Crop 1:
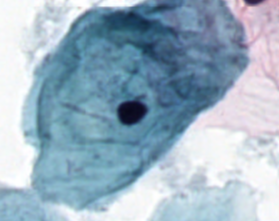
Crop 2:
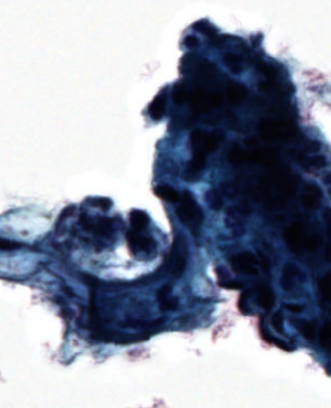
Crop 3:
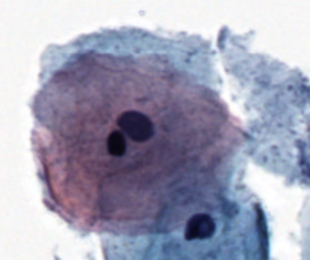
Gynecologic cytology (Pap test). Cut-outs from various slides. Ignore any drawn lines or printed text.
Crop 1: superficial squamous cell(s)
Crop 2: endocervical cell(s)
Crop 3: superficial squamous cell(s)